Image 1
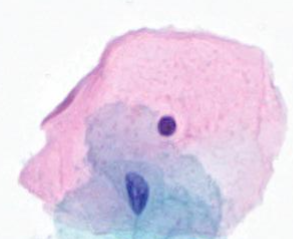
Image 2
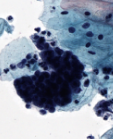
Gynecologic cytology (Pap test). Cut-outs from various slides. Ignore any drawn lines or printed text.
{"image_1": "superficial squamous cell(s)", "image_2": "atypical glandular cells, favor neoplastic"}